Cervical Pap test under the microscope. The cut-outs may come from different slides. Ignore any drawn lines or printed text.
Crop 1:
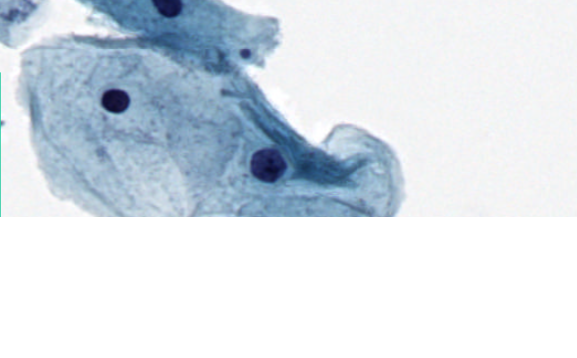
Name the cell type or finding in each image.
Seen here: intermediate squamous cell(s) (category: normal cellular component).
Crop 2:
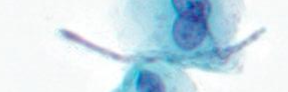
This shows Candida spp.
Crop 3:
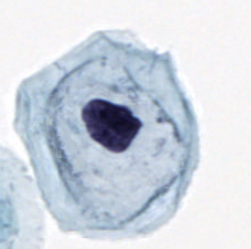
This shows atypical squamous cells of undetermined significance (ASC-US).
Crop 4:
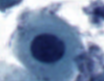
Parabasal cell(s). Category: normal cellular component.
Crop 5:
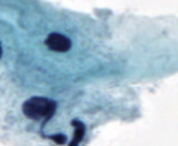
Superficial squamous cell(s). Category: normal cellular component.
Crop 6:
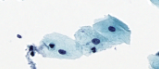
The finding here is intermediate squamous cell(s).
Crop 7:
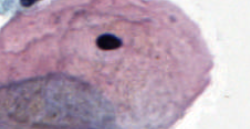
The finding here is superficial squamous cell(s).
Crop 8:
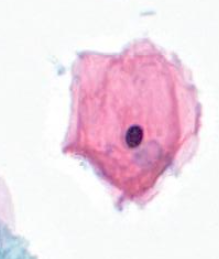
Superficial squamous cell(s).